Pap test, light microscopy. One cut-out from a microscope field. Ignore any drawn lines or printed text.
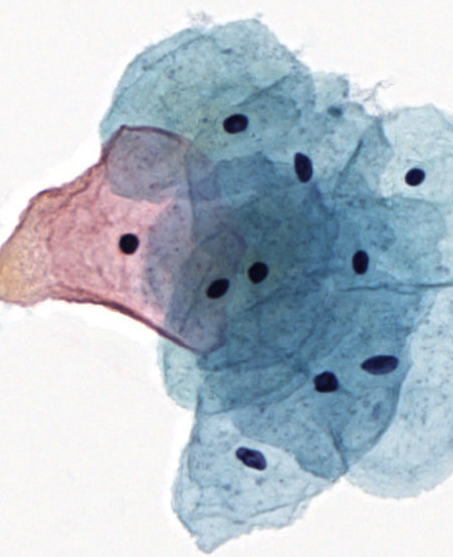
Interpretation: superficial squamous cell(s).